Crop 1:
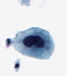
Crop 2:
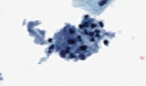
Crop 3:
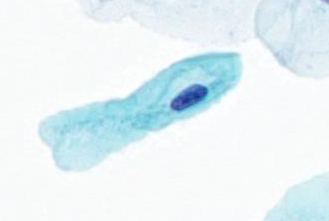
Cervical Pap test under the microscope.
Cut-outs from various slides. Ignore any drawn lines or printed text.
Crop 1: ASC-H
Crop 2: neutrophil(s)
Crop 3: intermediate squamous cell(s)